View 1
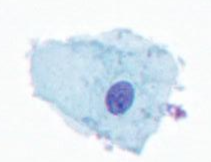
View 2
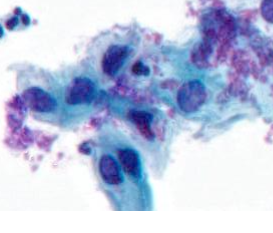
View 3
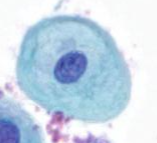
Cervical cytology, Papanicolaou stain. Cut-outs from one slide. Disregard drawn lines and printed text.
View 1: intermediate squamous cell(s)
View 2: atypical squamous cells, cannot exclude HSIL (ASC-H)
View 3: parabasal cell(s)